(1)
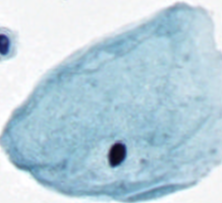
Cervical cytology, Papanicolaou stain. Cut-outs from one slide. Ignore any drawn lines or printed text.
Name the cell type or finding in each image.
Superficial squamous cell(s). Category: normal cellular component.
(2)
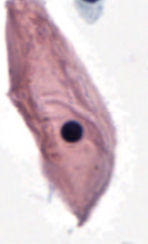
Seen here: superficial squamous cell(s) (category: normal cellular component).
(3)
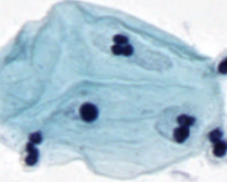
Read as superficial squamous cell(s).
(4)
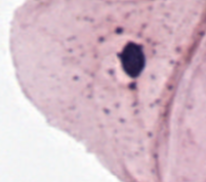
This shows superficial squamous cell(s).
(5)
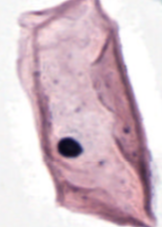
Read as superficial squamous cell(s).
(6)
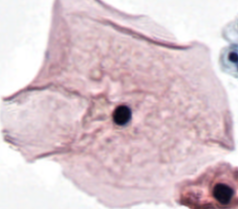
Superficial squamous cell(s). Category: normal cellular component.